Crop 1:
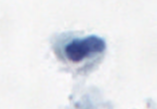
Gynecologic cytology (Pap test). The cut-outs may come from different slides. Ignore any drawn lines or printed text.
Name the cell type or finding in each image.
This shows histiocyte(s).
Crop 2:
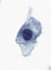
Read as LSIL.
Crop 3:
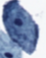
Gardnerella vaginalis (shift in flora suggestive of bacterial vaginosis).
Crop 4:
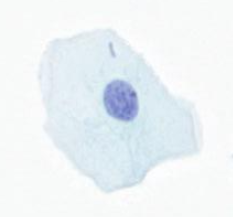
Read as intermediate squamous cell(s).